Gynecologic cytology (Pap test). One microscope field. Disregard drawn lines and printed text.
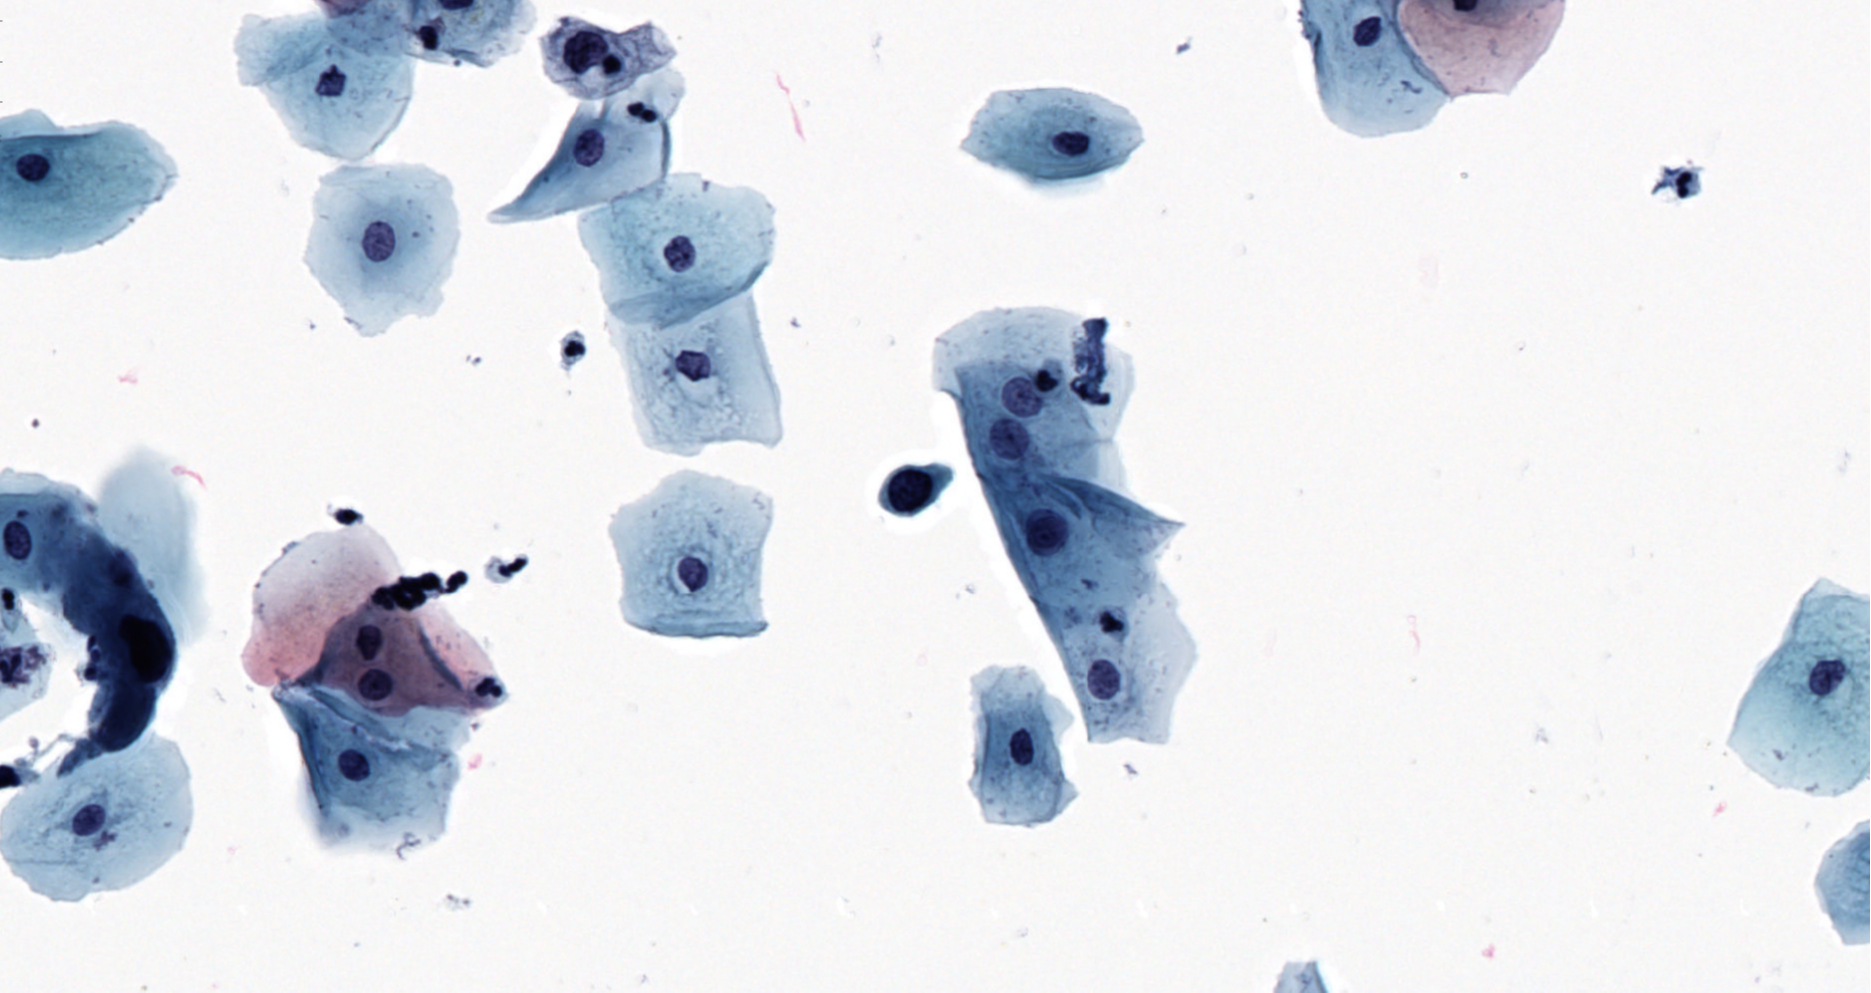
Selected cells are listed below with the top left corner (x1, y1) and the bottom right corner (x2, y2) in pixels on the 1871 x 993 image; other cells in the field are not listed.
LSIL at x1=504, y1=0, x2=707, y2=113
High-grade squamous intraepithelial lesion (HSIL) at x1=821, y1=431, x2=990, y2=557